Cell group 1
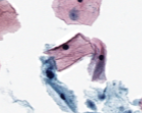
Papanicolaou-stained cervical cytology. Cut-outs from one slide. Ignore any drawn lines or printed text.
Finding: shift in flora suggestive of bacterial vaginosis
Category: organism
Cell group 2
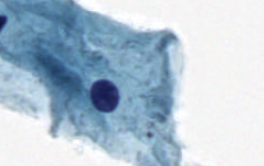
Finding: shift in flora suggestive of bacterial vaginosis
Category: organism
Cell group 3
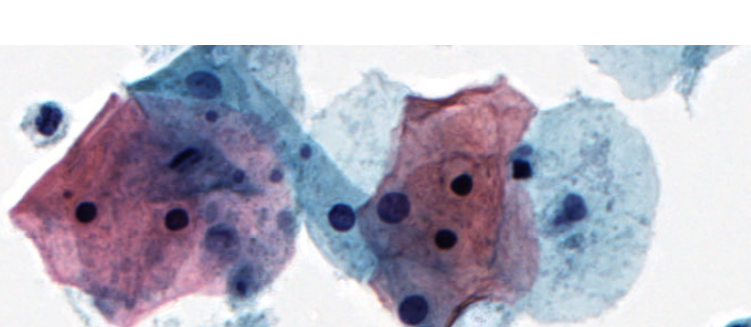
Finding: shift in flora suggestive of bacterial vaginosis
Category: organism